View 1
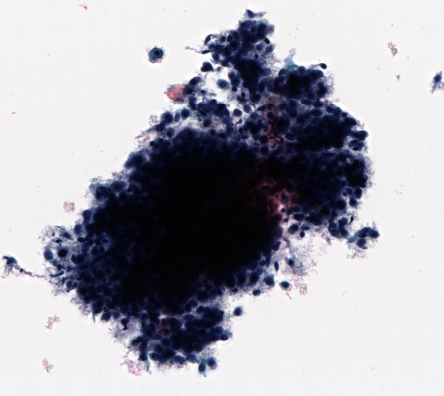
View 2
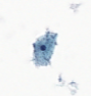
Papanicolaou-stained cervical cytology.
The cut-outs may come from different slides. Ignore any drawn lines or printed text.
View 1: atypical squamous cells, cannot exclude HSIL (ASC-H)
View 2: Gardnerella vaginalis (shift in flora suggestive of bacterial vaginosis)